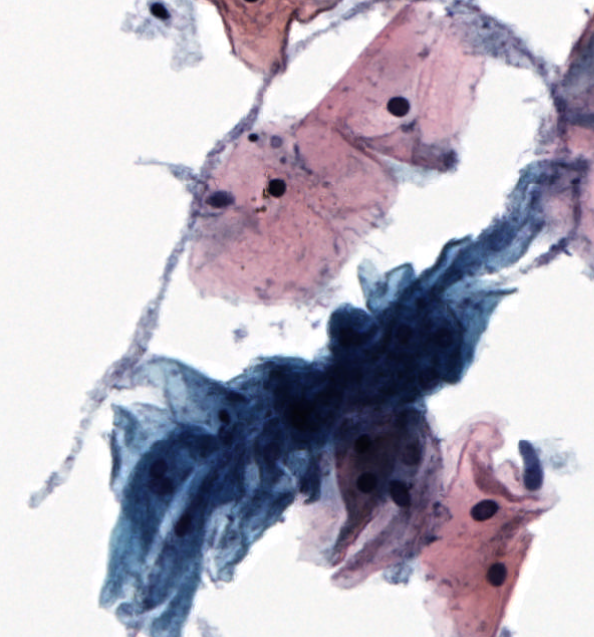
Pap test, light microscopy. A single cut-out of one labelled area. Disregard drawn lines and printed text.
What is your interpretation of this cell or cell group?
Candida spp. Category: organism.